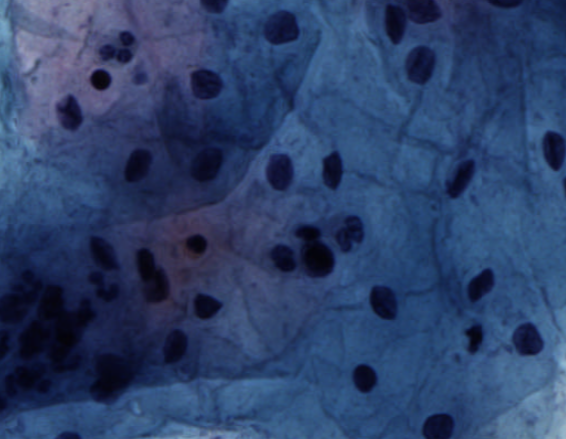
Cervical cytology, Papanicolaou stain.
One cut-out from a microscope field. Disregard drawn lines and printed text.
This shows intermediate squamous cell(s).